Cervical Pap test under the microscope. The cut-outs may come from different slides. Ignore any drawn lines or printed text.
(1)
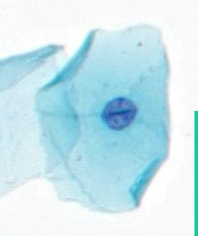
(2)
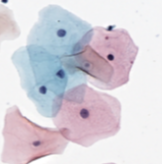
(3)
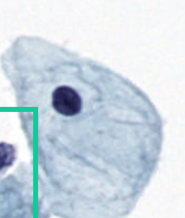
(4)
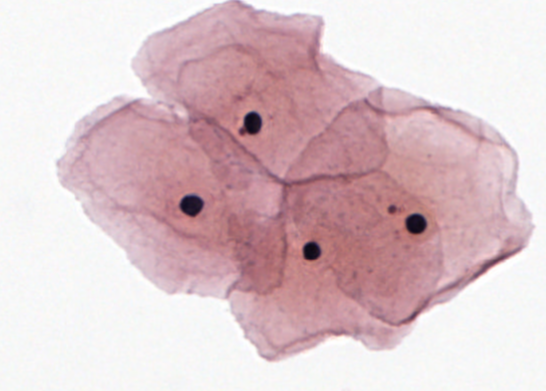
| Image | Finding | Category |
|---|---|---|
| 1 | intermediate squamous cell(s) | normal cellular component |
| 2 | intermediate squamous cell(s) | normal cellular component |
| 3 | superficial squamous cell(s) | normal cellular component |
| 4 | superficial squamous cell(s) | normal cellular component |